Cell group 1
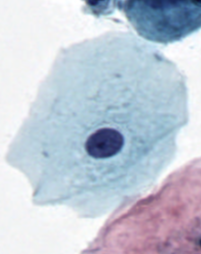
Papanicolaou-stained cervical cytology.
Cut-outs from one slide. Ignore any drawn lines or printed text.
Finding: intermediate squamous cell(s)
Category: normal cellular component
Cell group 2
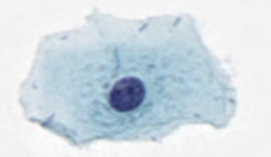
Finding: intermediate squamous cell(s)
Category: normal cellular component
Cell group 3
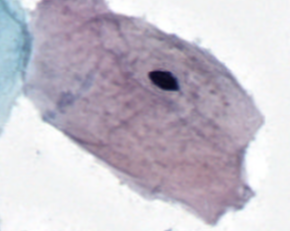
Finding: superficial squamous cell(s)
Category: normal cellular component